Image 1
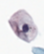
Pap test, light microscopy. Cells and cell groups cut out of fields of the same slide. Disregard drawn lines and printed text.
Read as superficial squamous cell(s).
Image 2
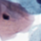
The finding here is superficial squamous cell(s).
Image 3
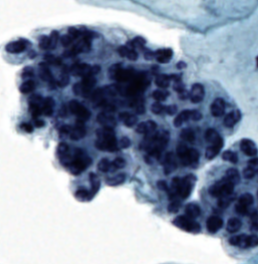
Polymorphonuclear neutrophil(s).
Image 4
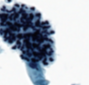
This shows polymorphonuclear neutrophil(s).
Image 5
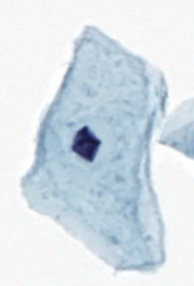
Seen here: superficial squamous cell(s) (category: normal cellular component).
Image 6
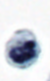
This shows polymorphonuclear neutrophil(s).